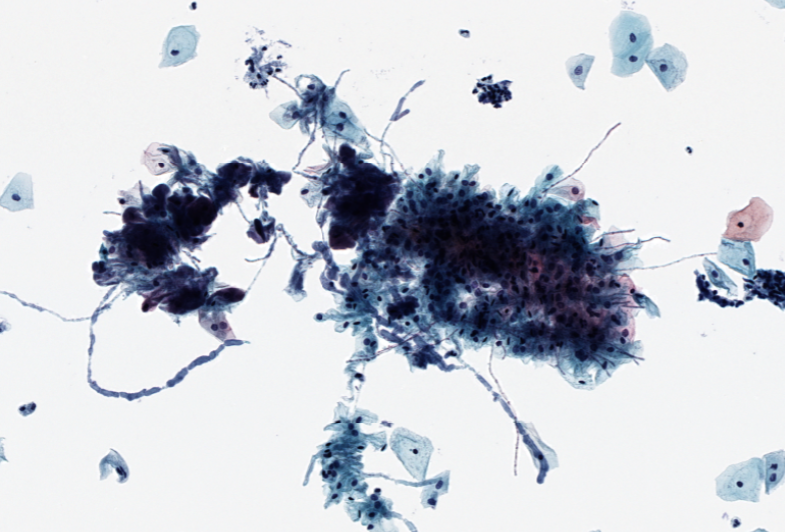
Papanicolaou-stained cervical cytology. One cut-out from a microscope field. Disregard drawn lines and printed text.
The finding here is Candida spp.